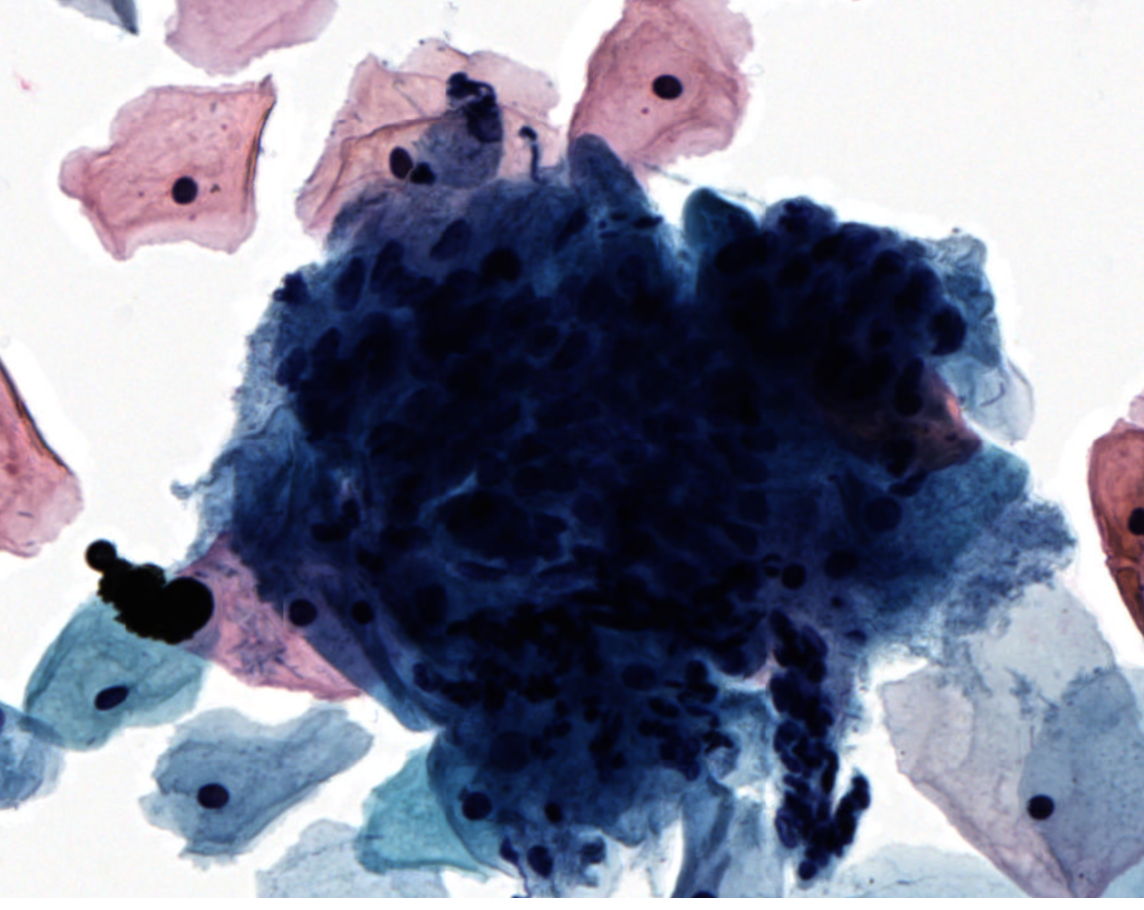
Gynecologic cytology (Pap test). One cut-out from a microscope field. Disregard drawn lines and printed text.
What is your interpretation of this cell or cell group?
Read as endocervical cells with repair.